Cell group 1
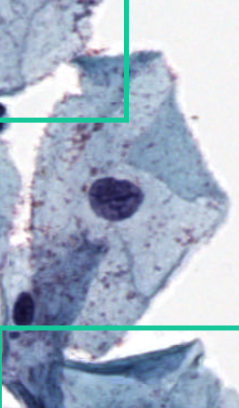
Gynecologic cytology (Pap test).
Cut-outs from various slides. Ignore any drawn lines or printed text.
Intermediate squamous cell(s).
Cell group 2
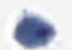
Trichomonas vaginalis. Category: organism.
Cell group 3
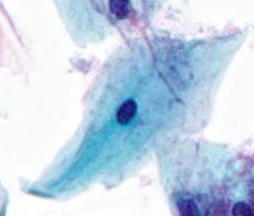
The finding here is fungal organisms morphologically consistent with Candida spp.
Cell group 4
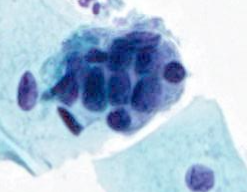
Endocervical cell(s).